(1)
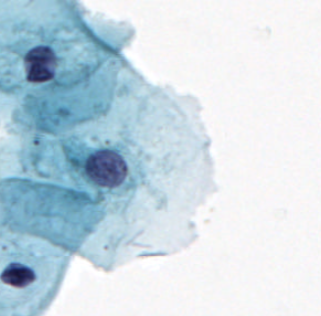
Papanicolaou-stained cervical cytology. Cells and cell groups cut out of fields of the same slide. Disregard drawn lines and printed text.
{"finding": "intermediate squamous cell(s)", "category": "normal cellular component"}
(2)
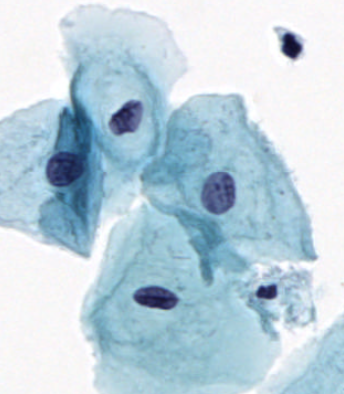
{"finding": "intermediate squamous cell(s)", "category": "normal cellular component"}
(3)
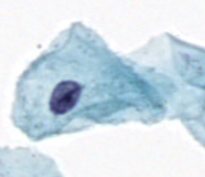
{"finding": "intermediate squamous cell(s)", "category": "normal cellular component"}
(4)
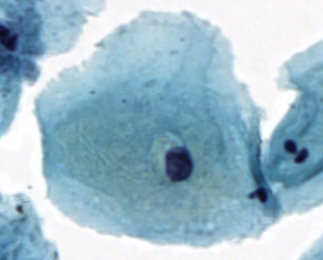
{"finding": "intermediate squamous cell(s)", "category": "normal cellular component"}